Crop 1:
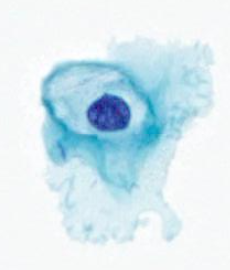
Cervical cytology, Papanicolaou stain.
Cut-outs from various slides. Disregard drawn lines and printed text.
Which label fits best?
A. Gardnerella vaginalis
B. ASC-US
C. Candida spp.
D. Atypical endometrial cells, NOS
B. ASC-US
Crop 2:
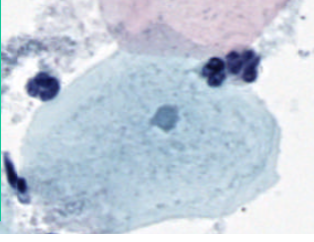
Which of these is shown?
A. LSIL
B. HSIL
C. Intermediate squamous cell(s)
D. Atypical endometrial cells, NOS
C. Intermediate squamous cell(s)